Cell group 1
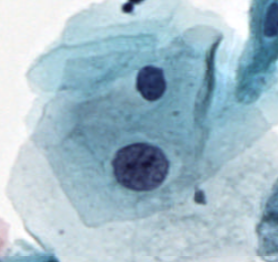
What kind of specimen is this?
Papanicolaou-stained cervical cytology.
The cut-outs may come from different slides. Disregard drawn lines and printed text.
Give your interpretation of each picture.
Read as squamous cell(s) with repair.
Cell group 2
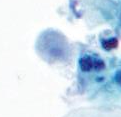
The finding here is Trichomonas vaginalis.
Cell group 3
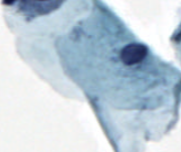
This shows superficial squamous cell(s).
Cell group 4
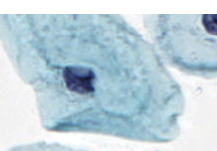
Intermediate squamous cell(s). Category: normal cellular component.
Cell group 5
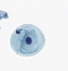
Parabasal cell(s). Category: normal cellular component.